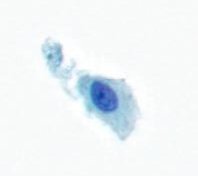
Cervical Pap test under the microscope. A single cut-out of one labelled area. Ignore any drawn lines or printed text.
Squamous metaplasia.